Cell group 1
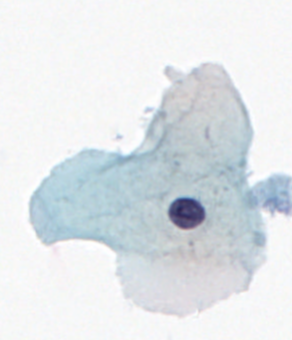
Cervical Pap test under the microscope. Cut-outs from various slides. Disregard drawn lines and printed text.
Intermediate squamous cell(s). Category: normal cellular component.
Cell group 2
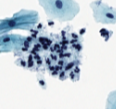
Read as neutrophil(s).
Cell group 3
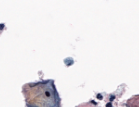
Read as Trichomonas vaginalis.
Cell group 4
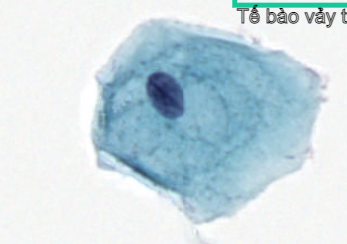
This shows intermediate squamous cell(s).
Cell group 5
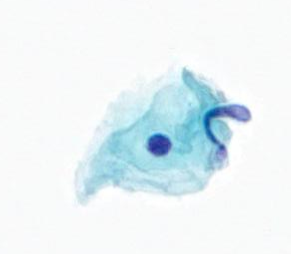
This shows intermediate squamous cell(s).
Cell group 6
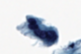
Seen here: ASC-H (category: epithelial cell abnormality, squamous).